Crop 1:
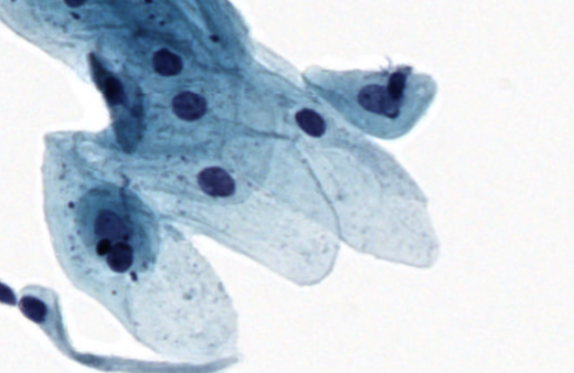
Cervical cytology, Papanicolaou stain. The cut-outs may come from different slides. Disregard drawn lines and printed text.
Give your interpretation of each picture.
Intermediate squamous cell(s).
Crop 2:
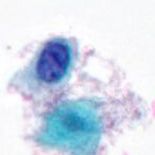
Read as HSIL.
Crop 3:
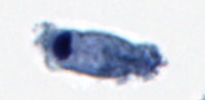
The finding here is endocervical cell(s).